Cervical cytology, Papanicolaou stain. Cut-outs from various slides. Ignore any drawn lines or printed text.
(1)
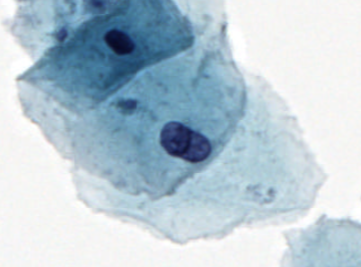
Finding: intermediate squamous cell(s)
Category: normal cellular component
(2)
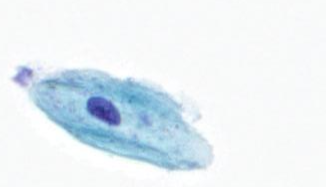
Finding: intermediate squamous cell(s)
Category: normal cellular component
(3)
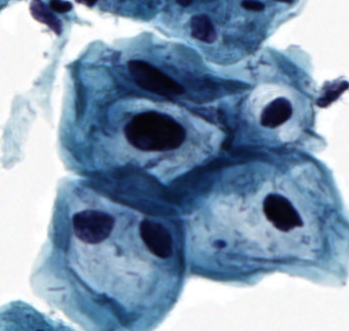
Finding: LSIL
Category: epithelial cell abnormality, squamous
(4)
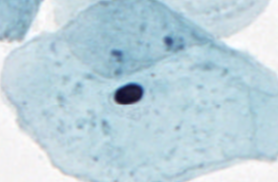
Finding: superficial squamous cell(s)
Category: normal cellular component